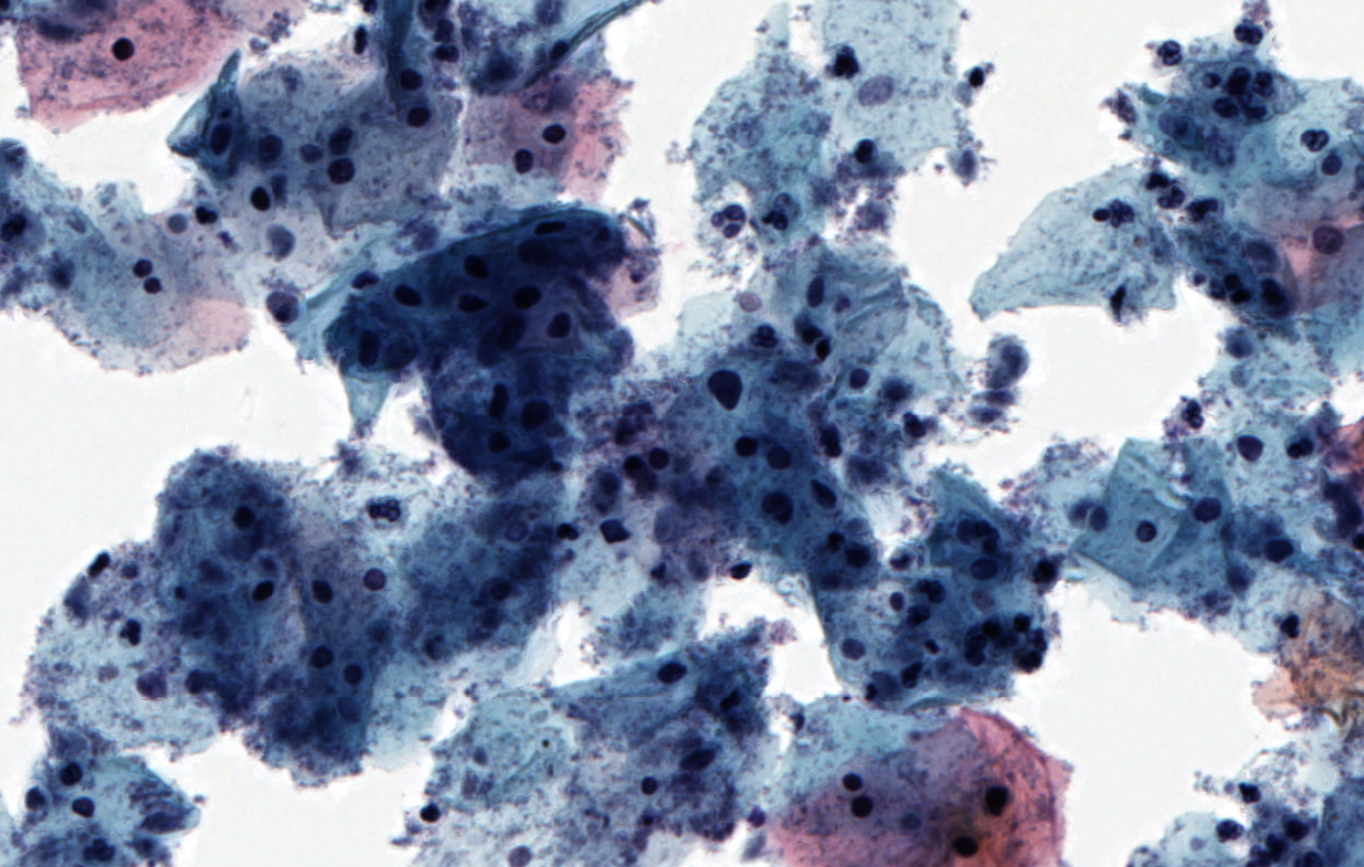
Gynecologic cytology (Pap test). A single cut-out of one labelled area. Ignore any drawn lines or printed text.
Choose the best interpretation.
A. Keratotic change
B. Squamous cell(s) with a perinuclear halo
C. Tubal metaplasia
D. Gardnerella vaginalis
D. Gardnerella vaginalis